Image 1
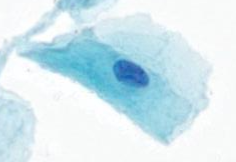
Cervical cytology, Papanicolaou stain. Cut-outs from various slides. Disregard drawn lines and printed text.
Finding: intermediate squamous cell(s)
Category: normal cellular component
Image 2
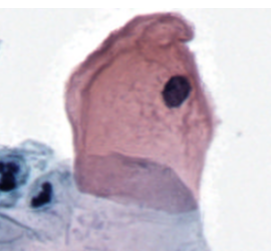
Finding: superficial squamous cell(s)
Category: normal cellular component
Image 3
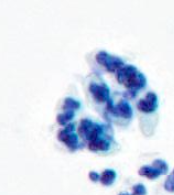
Finding: neutrophil(s)